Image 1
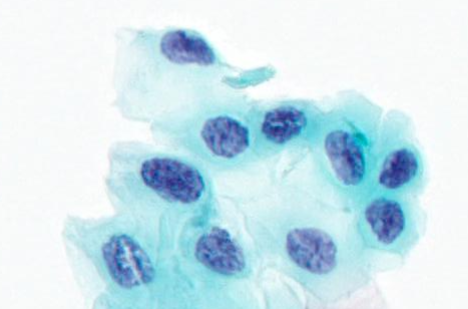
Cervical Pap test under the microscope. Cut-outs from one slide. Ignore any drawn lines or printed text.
LSIL. Category: epithelial cell abnormality, squamous.
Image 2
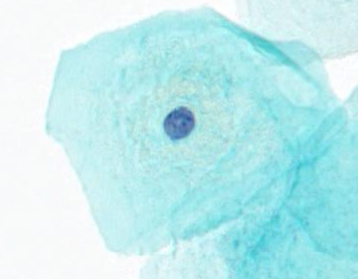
Seen here: intermediate squamous cell(s) (category: normal cellular component).
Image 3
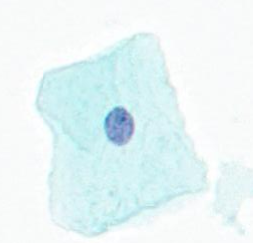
The finding here is intermediate squamous cell(s).
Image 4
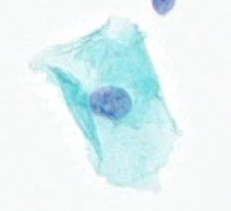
The finding here is intermediate squamous cell(s).
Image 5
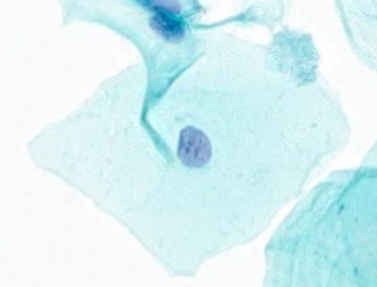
Interpretation: intermediate squamous cell(s).